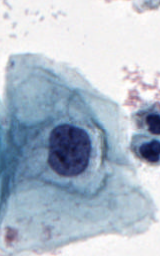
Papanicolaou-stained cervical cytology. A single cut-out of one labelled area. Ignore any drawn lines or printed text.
Finding: atypical squamous cells of undetermined significance (ASC-US)
Category: epithelial cell abnormality, squamous